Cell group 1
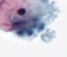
Cervical Pap test under the microscope.
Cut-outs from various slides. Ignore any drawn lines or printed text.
Seen here: Trichomonas vaginalis (category: organism).
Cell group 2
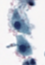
The finding here is squamous metaplasia.
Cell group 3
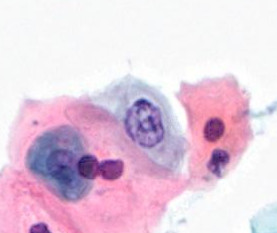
Seen here: cellular changes consistent with herpes simplex virus (category: organism).
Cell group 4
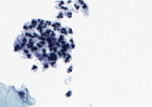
This shows polymorphonuclear neutrophil(s).
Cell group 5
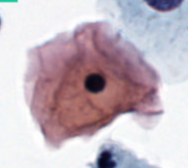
Read as superficial squamous cell(s).
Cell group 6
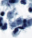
Trichomonas vaginalis. Category: organism.
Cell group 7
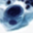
HSIL.
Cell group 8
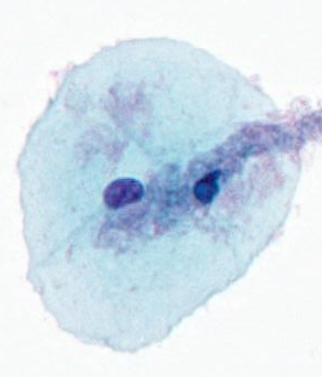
Read as intermediate squamous cell(s).